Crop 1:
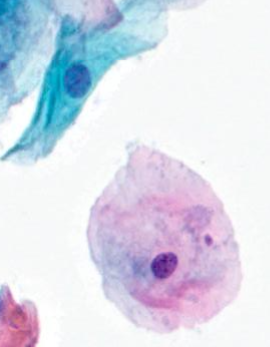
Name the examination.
Gynecologic cytology (Pap test).
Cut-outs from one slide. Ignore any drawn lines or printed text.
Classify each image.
This shows superficial squamous cell(s).
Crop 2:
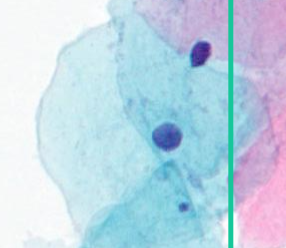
Seen here: intermediate squamous cell(s) (category: normal cellular component).
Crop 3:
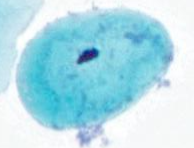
Superficial squamous cell(s). Category: normal cellular component.
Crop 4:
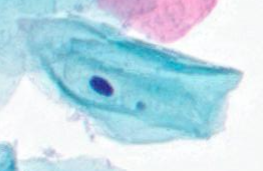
Superficial squamous cell(s). Category: normal cellular component.